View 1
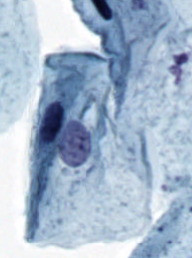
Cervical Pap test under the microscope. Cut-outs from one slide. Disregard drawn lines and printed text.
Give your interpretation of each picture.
The finding here is intermediate squamous cell(s).
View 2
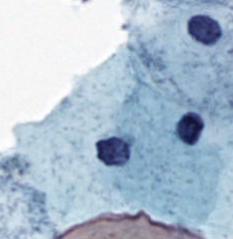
Interpretation: intermediate squamous cell(s).
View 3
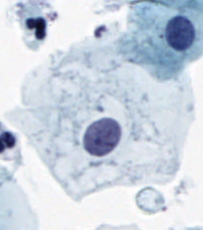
The finding here is intermediate squamous cell(s).
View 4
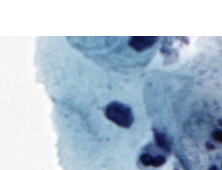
The finding here is intermediate squamous cell(s).
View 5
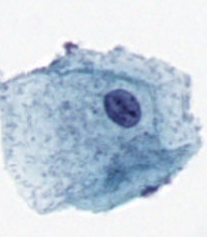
Seen here: intermediate squamous cell(s) (category: normal cellular component).
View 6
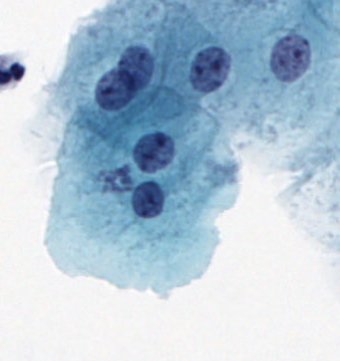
Intermediate squamous cell(s). Category: normal cellular component.